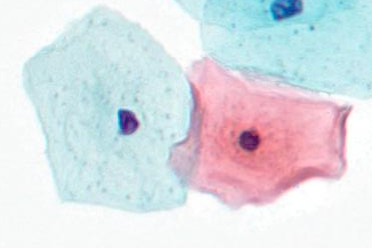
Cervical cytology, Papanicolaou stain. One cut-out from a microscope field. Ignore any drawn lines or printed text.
Finding: superficial squamous cell(s)
Category: normal cellular component